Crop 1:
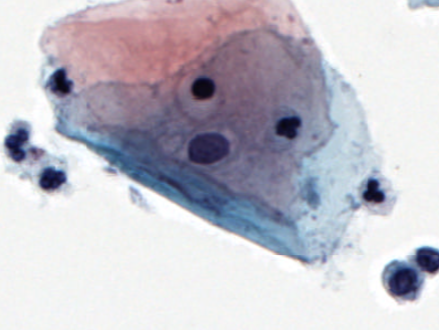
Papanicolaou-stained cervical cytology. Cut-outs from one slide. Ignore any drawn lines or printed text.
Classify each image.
Intermediate squamous cell(s). Category: normal cellular component.
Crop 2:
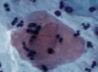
Read as superficial squamous cell(s).
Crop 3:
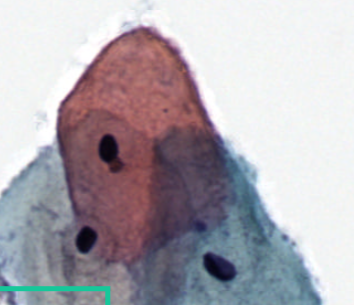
Interpretation: superficial squamous cell(s).